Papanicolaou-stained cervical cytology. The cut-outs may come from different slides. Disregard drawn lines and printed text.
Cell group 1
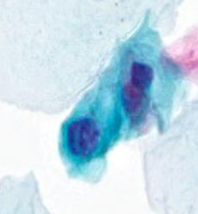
Finding: ASC-US
Category: epithelial cell abnormality, squamous
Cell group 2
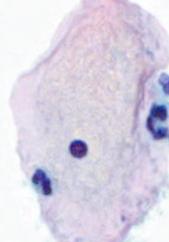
Finding: superficial squamous cell(s)
Category: normal cellular component
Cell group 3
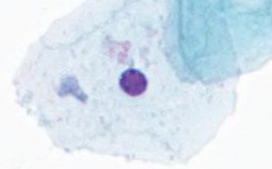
Finding: superficial squamous cell(s)
Category: normal cellular component
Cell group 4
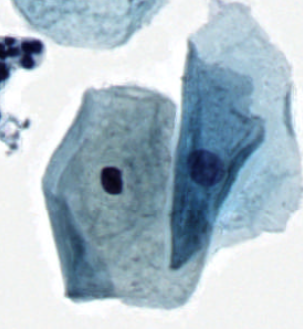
Finding: intermediate squamous cell(s)
Category: normal cellular component
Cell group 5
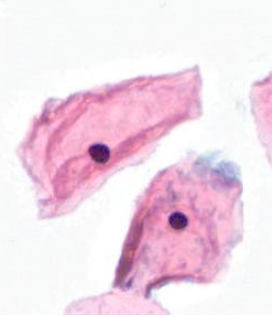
Finding: superficial squamous cell(s)
Category: normal cellular component
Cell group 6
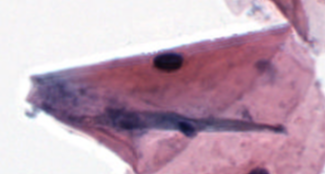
Finding: superficial squamous cell(s)
Category: normal cellular component
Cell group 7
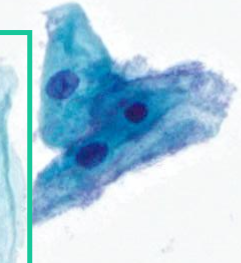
Finding: Gardnerella vaginalis (shift in flora suggestive of bacterial vaginosis)
Category: organism
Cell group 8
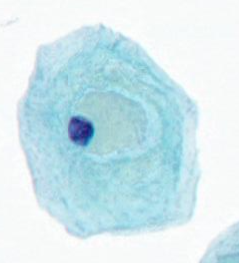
Finding: superficial squamous cell(s)
Category: normal cellular component